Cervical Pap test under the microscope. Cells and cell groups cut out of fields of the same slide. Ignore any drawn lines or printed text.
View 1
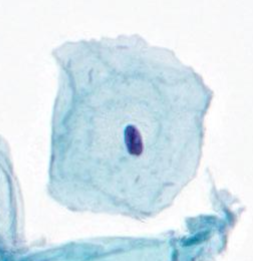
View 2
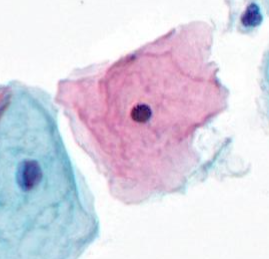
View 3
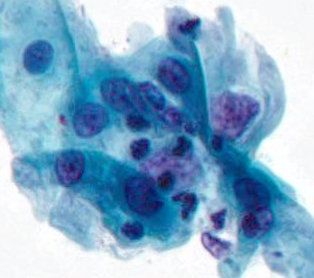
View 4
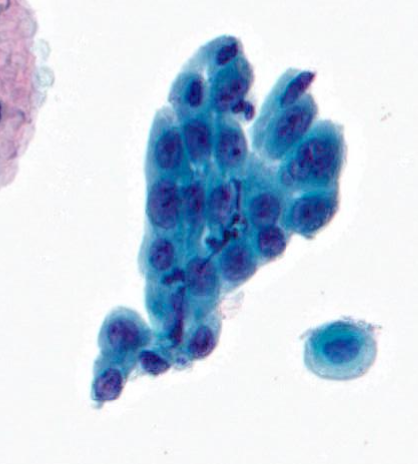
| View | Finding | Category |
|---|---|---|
| 1 | superficial squamous cell(s) | normal cellular component |
| 2 | superficial squamous cell(s) | normal cellular component |
| 3 | squamous cell(s) with repair | non-neoplastic finding |
| 4 | endocervical cells with repair | non-neoplastic finding |